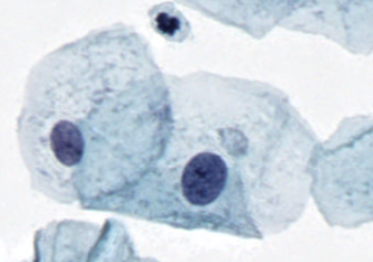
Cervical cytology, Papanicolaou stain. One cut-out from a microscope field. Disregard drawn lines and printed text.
The finding here is intermediate squamous cell(s).